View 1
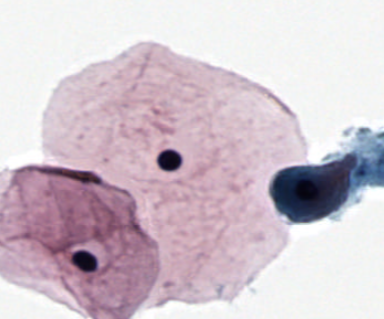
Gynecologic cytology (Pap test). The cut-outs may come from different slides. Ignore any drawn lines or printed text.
{"finding": "superficial squamous cell(s)", "category": "normal cellular component"}
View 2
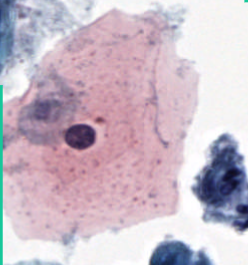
{"finding": "superficial squamous cell(s)", "category": "normal cellular component"}
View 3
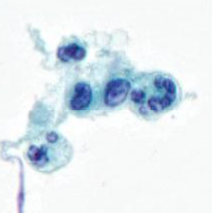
{"finding": "neutrophil(s)"}
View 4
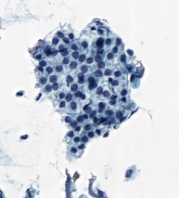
{"finding": "endocervical cell(s)", "category": "normal cellular component"}
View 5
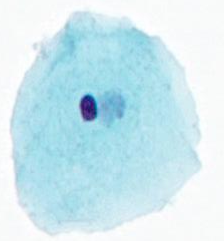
{"finding": "superficial squamous cell(s)", "category": "normal cellular component"}
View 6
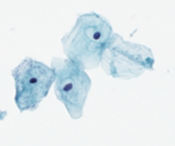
{"finding": "superficial squamous cell(s)", "category": "normal cellular component"}